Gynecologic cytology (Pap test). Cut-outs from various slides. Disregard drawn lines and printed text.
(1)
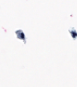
Read as polymorphonuclear neutrophil(s).
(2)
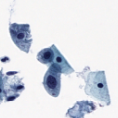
Squamous metaplasia.